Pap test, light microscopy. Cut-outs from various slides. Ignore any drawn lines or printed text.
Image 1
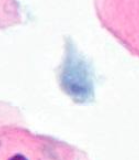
Interpretation: Trichomonas vaginalis.
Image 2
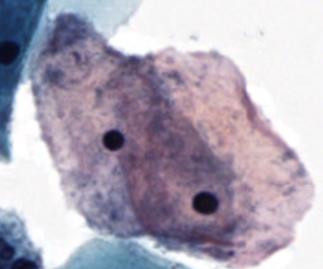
Interpretation: Gardnerella vaginalis.
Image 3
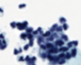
Read as neutrophil(s).
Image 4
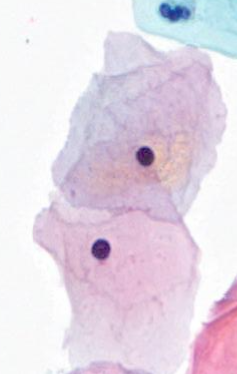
This shows superficial squamous cell(s).
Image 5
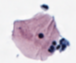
The finding here is superficial squamous cell(s).